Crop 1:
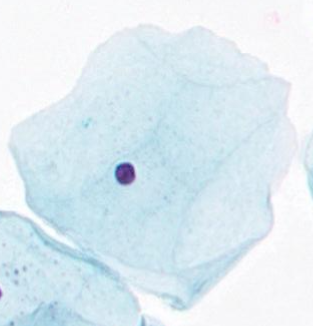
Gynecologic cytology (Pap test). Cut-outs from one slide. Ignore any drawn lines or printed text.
The finding here is superficial squamous cell(s).
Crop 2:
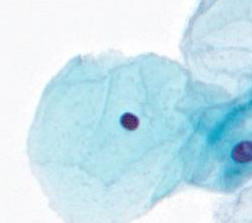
Superficial squamous cell(s). Category: normal cellular component.
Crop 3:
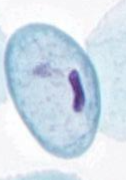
Read as intermediate squamous cell(s).
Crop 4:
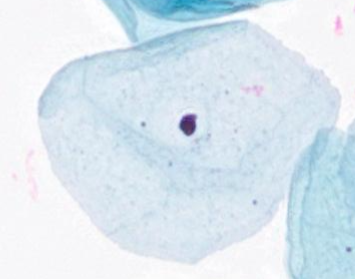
Seen here: superficial squamous cell(s) (category: normal cellular component).
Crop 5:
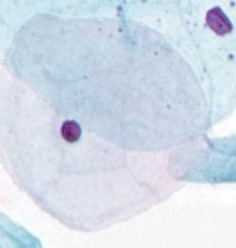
Read as superficial squamous cell(s).
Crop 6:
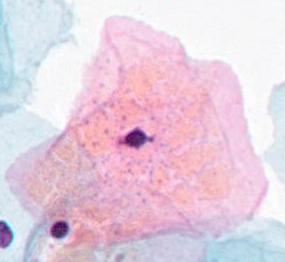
Interpretation: superficial squamous cell(s).
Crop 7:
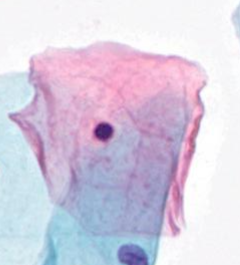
Seen here: superficial squamous cell(s) (category: normal cellular component).